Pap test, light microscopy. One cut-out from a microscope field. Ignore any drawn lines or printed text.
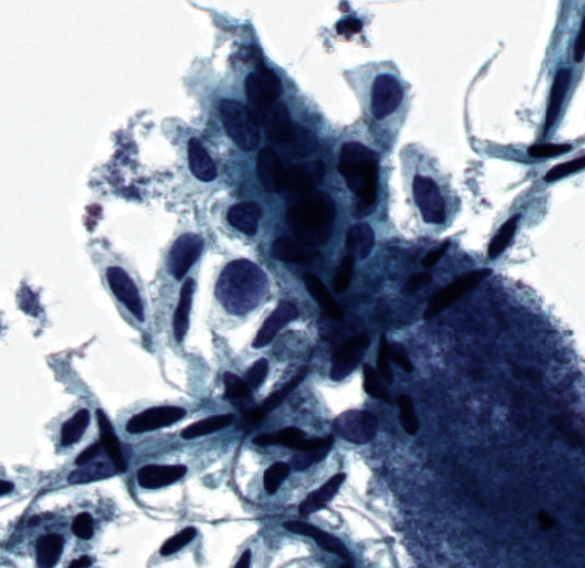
Interpretation: squamous cell carcinoma (SCC).